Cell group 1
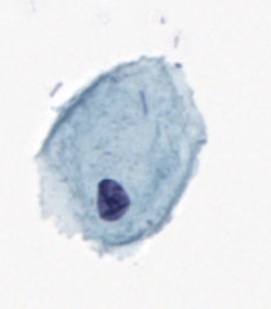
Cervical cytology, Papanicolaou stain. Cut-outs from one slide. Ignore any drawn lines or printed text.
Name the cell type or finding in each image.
Intermediate squamous cell(s). Category: normal cellular component.
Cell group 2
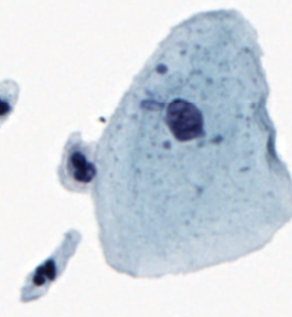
Read as intermediate squamous cell(s).
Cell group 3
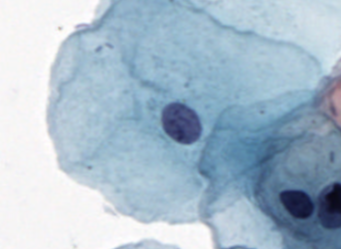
Read as intermediate squamous cell(s).
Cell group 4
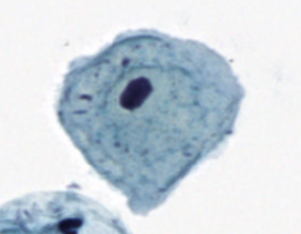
The finding here is intermediate squamous cell(s).